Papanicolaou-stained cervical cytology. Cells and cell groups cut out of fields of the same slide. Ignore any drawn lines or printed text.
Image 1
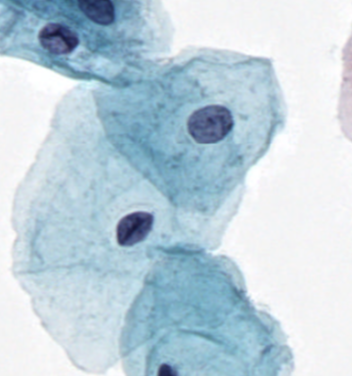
Finding: intermediate squamous cell(s)
Category: normal cellular component
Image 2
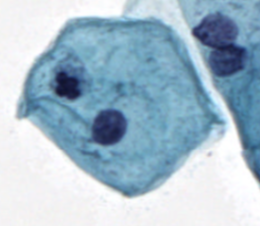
Finding: intermediate squamous cell(s)
Category: normal cellular component